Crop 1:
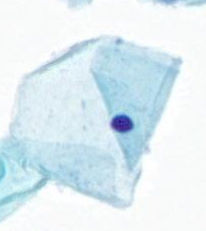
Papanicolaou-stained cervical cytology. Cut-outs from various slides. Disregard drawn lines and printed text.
Read as intermediate squamous cell(s).
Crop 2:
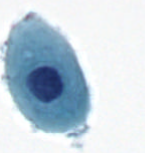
Parabasal cell(s).
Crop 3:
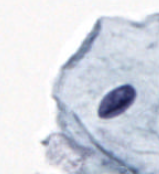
This shows intermediate squamous cell(s).